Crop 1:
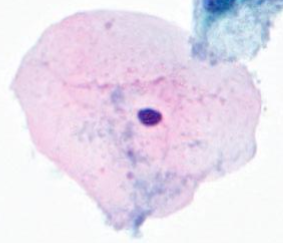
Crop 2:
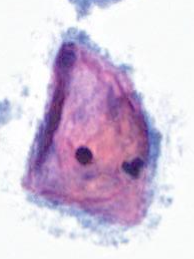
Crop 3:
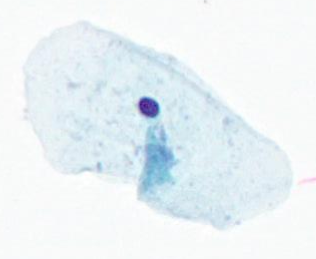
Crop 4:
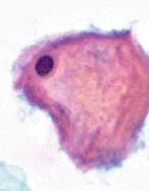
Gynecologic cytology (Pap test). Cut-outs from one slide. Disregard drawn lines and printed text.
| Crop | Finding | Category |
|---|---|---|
| 1 | superficial squamous cell(s) | normal cellular component |
| 2 | superficial squamous cell(s) | normal cellular component |
| 3 | intermediate squamous cell(s) | normal cellular component |
| 4 | superficial squamous cell(s) | normal cellular component |